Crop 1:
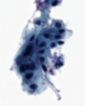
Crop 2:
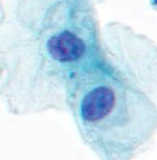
Cervical cytology, Papanicolaou stain.
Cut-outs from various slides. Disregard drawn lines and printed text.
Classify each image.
Crop 1: ASC-H
Crop 2: intermediate squamous cell(s)